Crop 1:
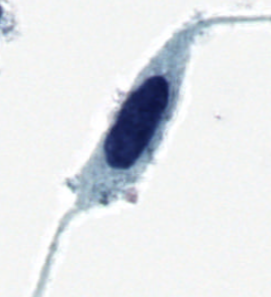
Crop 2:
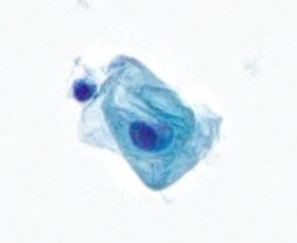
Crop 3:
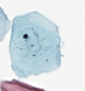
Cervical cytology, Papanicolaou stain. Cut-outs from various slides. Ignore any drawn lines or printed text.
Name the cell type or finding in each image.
Crop 1: HSIL
Crop 2: intermediate squamous cell(s)
Crop 3: superficial squamous cell(s)